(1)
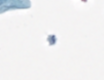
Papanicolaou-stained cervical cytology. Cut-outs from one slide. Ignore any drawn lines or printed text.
The finding here is Trichomonas vaginalis.
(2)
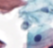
Trichomonas vaginalis.
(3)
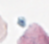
Seen here: Trichomonas vaginalis (category: organism).
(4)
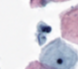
Read as Trichomonas vaginalis.